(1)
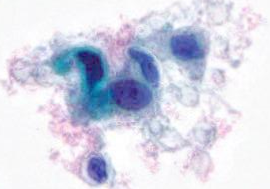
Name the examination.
Cervical Pap test under the microscope.
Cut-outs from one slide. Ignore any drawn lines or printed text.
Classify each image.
Seen here: high-grade squamous intraepithelial lesion (HSIL) (category: epithelial cell abnormality, squamous).
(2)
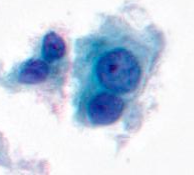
Seen here: high-grade squamous intraepithelial lesion (HSIL) (category: epithelial cell abnormality, squamous).
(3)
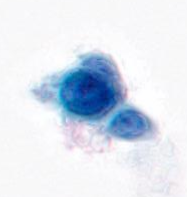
Interpretation: high-grade squamous intraepithelial lesion (HSIL).